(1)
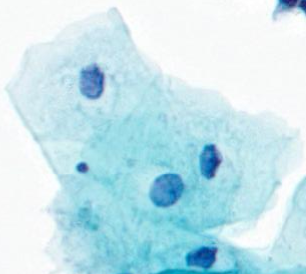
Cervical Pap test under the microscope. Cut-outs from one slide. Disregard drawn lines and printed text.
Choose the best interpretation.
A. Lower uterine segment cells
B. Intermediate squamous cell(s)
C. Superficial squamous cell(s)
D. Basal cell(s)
B. Intermediate squamous cell(s)
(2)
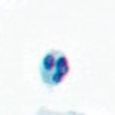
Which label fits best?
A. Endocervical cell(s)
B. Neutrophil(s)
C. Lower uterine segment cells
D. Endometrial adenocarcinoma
B. Neutrophil(s)
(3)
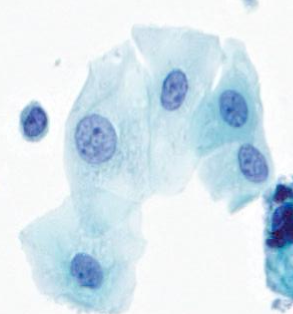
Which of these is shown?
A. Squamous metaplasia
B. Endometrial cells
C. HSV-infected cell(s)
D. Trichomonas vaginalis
A. Squamous metaplasia